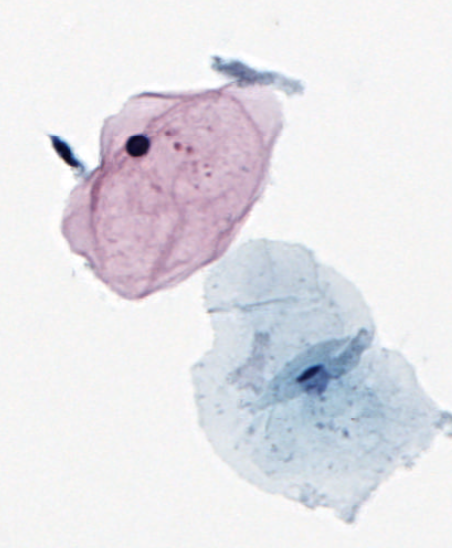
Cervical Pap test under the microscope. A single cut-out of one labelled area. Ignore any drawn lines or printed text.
Finding: superficial squamous cell(s)
Category: normal cellular component